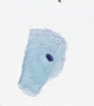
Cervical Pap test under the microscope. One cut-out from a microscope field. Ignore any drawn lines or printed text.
Interpretation: intermediate squamous cell(s).